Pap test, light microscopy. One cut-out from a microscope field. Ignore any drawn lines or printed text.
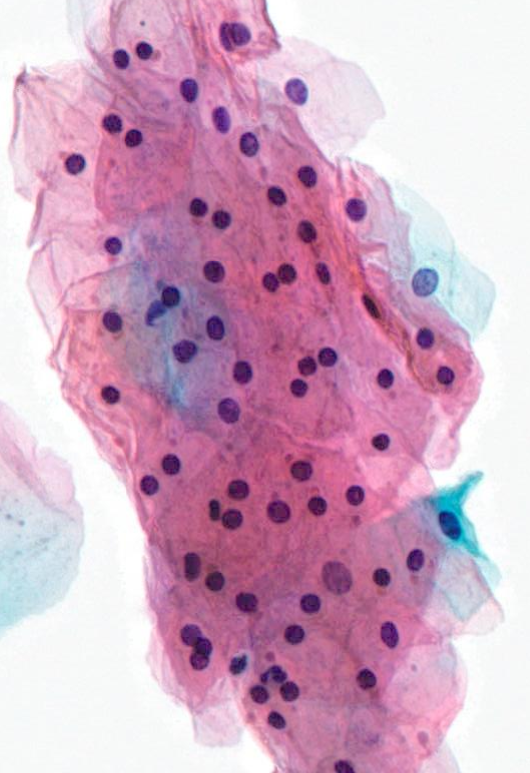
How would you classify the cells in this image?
Superficial squamous cell(s). Category: normal cellular component.